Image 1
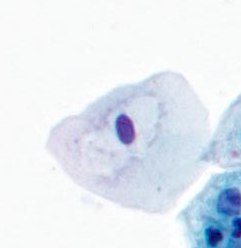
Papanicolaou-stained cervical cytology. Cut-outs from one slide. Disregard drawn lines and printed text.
Interpretation: squamous cell(s) with a perinuclear halo.
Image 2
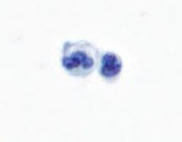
The finding here is neutrophil(s).
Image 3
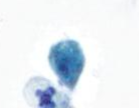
Trichomonas vaginalis.
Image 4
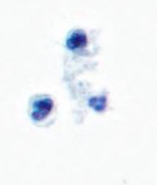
This shows neutrophil(s).
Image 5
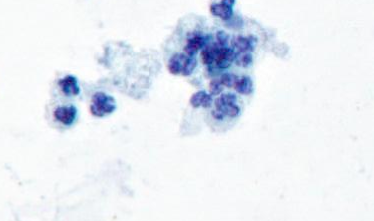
This shows neutrophil(s).
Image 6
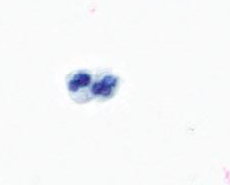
The finding here is neutrophil(s).
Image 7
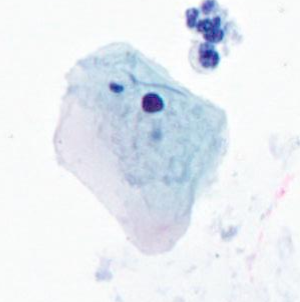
This shows superficial squamous cell(s).
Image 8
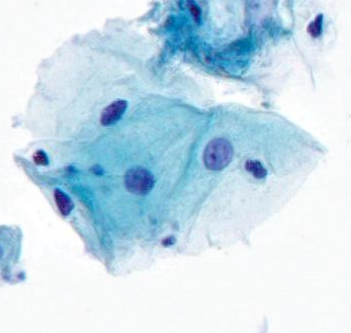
The finding here is intermediate squamous cell(s).